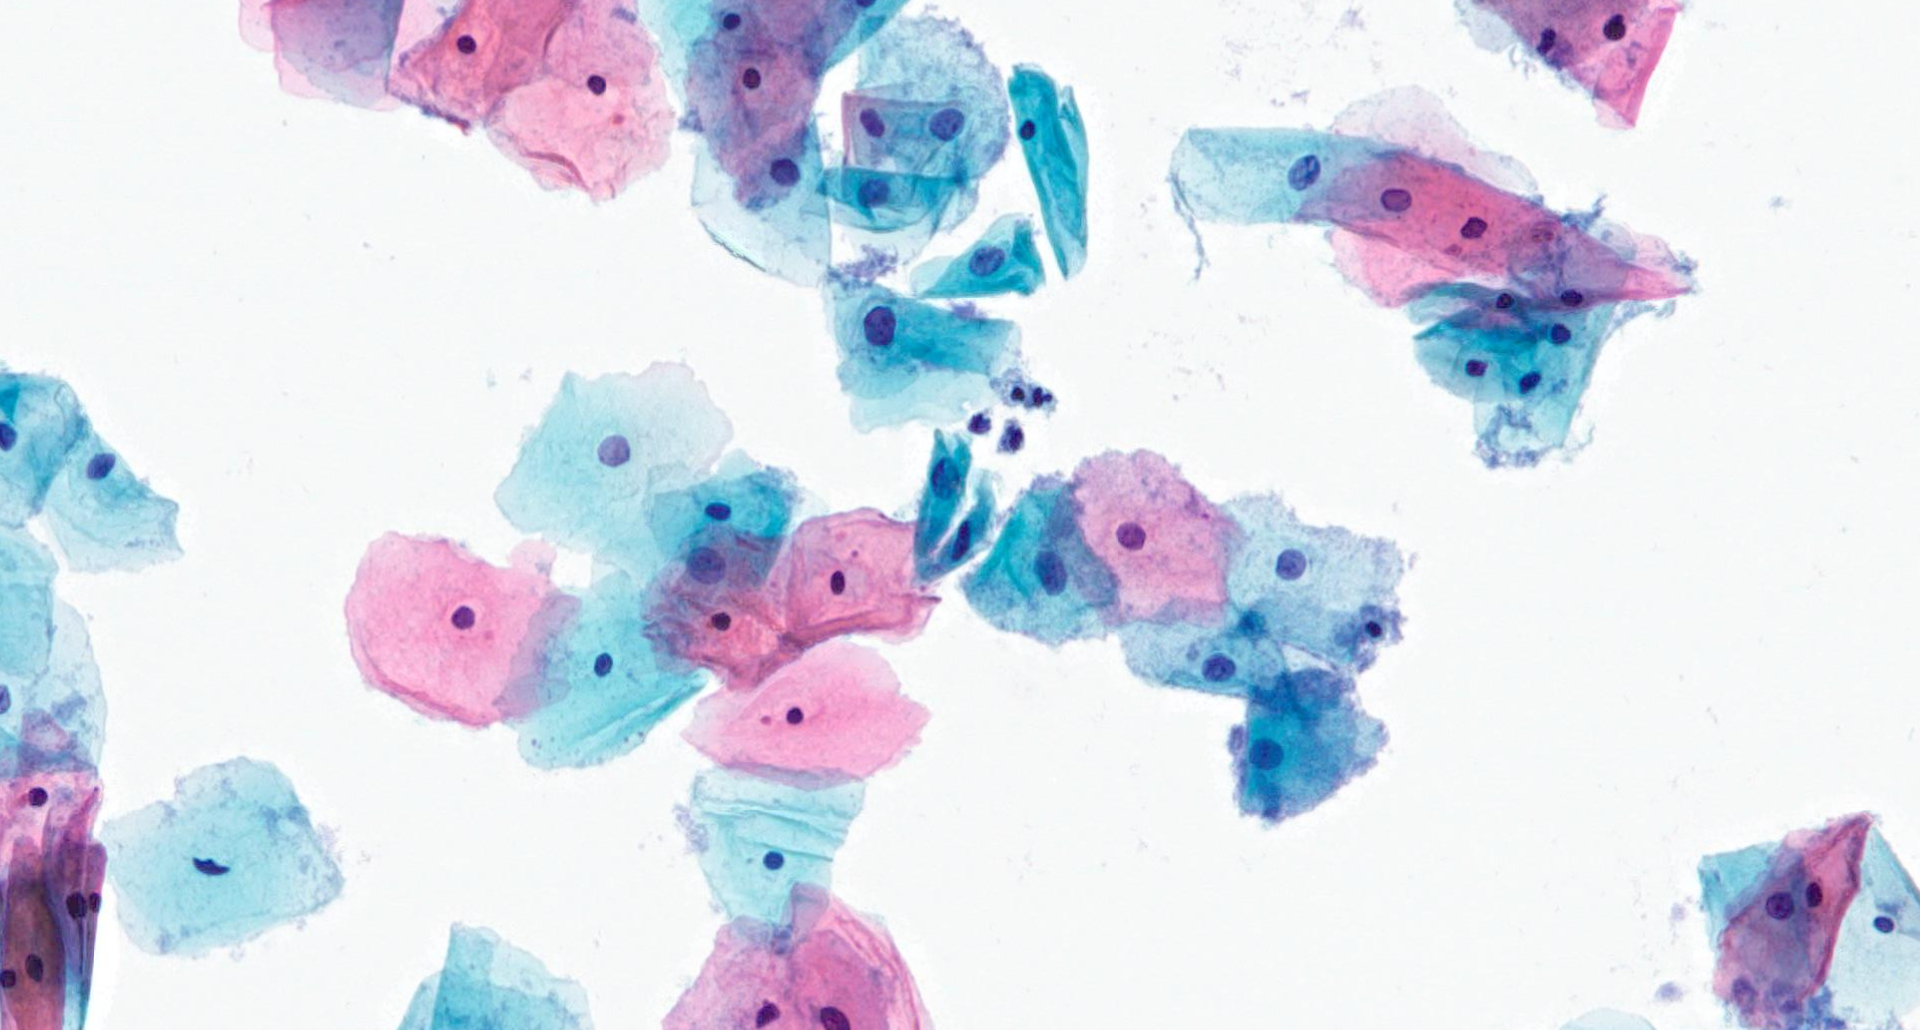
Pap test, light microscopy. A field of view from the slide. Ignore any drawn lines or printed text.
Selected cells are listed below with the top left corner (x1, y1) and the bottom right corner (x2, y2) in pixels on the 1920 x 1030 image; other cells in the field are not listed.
- x1=70, y1=742, x2=374, y2=949: superficial squamous cell(s)
- x1=483, y1=347, x2=729, y2=561: intermediate squamous cell(s)
- x1=794, y1=191, x2=1056, y2=435: intermediate squamous cell(s)
- x1=947, y1=437, x2=1448, y2=861: intermediate squamous cell(s)
- x1=1150, y1=72, x2=1464, y2=263: intermediate squamous cell(s)